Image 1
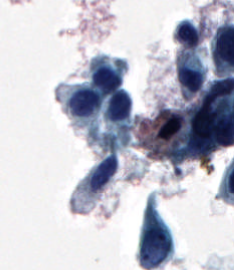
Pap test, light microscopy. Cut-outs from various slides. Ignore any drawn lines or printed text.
Finding: squamous cell carcinoma
Category: epithelial cell abnormality, squamous
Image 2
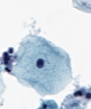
Finding: intermediate squamous cell(s)
Category: normal cellular component
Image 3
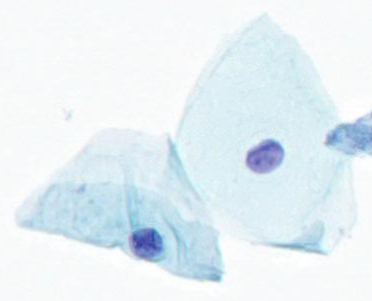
Finding: ASC-US
Category: epithelial cell abnormality, squamous